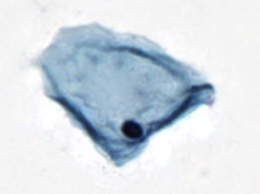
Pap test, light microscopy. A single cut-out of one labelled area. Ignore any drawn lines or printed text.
{"finding": "intermediate squamous cell(s)", "category": "normal cellular component"}